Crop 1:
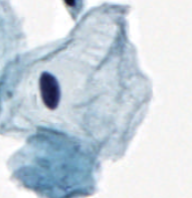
Gynecologic cytology (Pap test).
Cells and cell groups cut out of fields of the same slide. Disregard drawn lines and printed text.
Read as superficial squamous cell(s).
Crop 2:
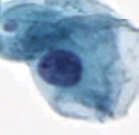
Interpretation: intermediate squamous cell(s).
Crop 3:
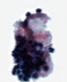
Read as polymorphonuclear neutrophil(s).
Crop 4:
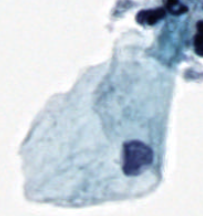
Interpretation: intermediate squamous cell(s).
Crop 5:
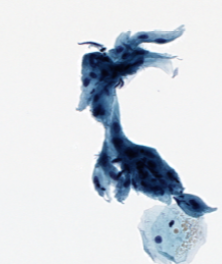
Squamous cell(s) with repair. Category: non-neoplastic finding.
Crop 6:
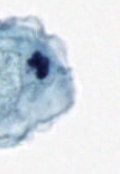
Superficial squamous cell(s). Category: normal cellular component.
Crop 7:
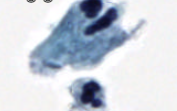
Interpretation: squamous cell(s) with repair.
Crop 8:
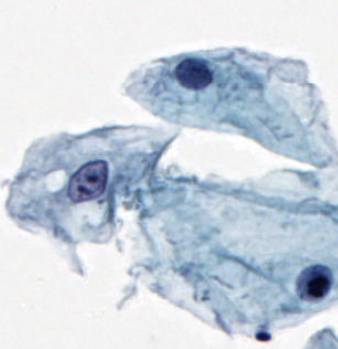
Interpretation: intermediate squamous cell(s).